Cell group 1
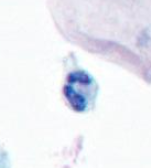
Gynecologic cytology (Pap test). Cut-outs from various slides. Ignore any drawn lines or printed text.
The finding here is polymorphonuclear neutrophil(s).
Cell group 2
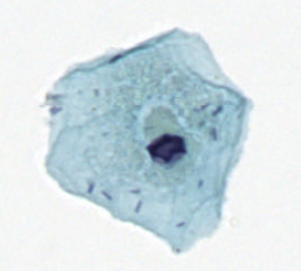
This shows intermediate squamous cell(s).
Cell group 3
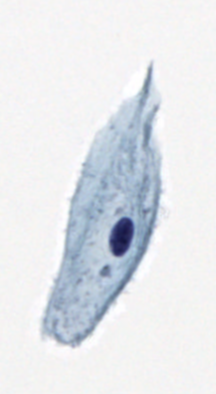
This shows superficial squamous cell(s).
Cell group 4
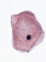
Superficial squamous cell(s). Category: normal cellular component.
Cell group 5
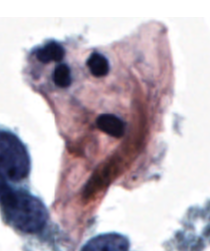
Superficial squamous cell(s).
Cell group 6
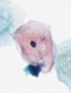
Seen here: superficial squamous cell(s) (category: normal cellular component).